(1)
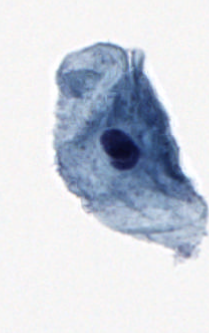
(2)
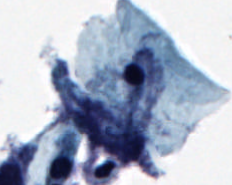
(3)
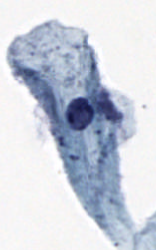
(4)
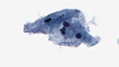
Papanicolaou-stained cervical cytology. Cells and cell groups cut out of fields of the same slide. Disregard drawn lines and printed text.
Image 1: intermediate squamous cell(s)
Image 2: intermediate squamous cell(s)
Image 3: intermediate squamous cell(s)
Image 4: Gardnerella vaginalis